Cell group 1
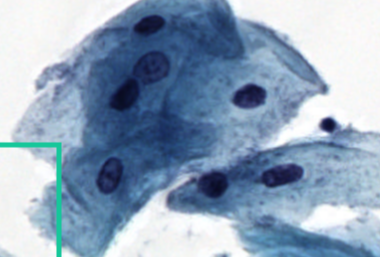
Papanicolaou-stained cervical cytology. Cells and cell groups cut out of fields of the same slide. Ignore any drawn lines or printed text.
Finding: intermediate squamous cell(s)
Category: normal cellular component
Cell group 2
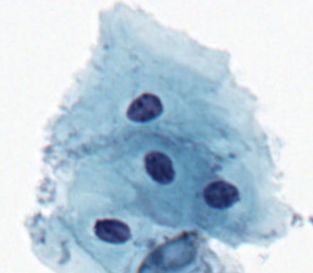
Finding: intermediate squamous cell(s)
Category: normal cellular component
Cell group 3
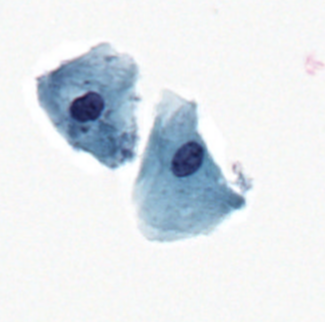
Finding: intermediate squamous cell(s)
Category: normal cellular component
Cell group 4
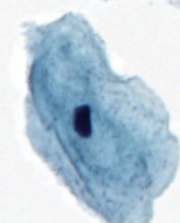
Finding: superficial squamous cell(s)
Category: normal cellular component
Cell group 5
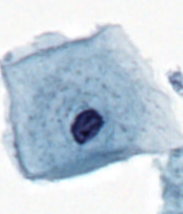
Finding: intermediate squamous cell(s)
Category: normal cellular component
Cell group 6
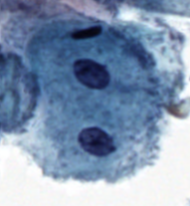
Finding: intermediate squamous cell(s)
Category: normal cellular component